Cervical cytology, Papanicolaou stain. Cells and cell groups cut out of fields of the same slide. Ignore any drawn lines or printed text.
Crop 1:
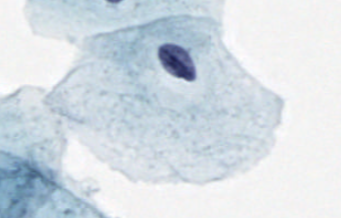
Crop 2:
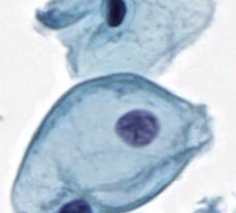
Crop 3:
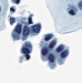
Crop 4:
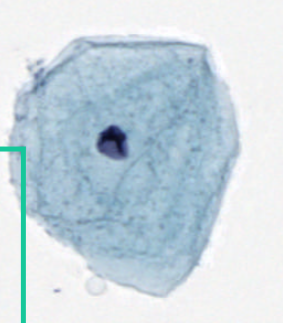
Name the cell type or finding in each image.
Crop 1: intermediate squamous cell(s)
Crop 2: intermediate squamous cell(s)
Crop 3: endocervical cell(s)
Crop 4: intermediate squamous cell(s)